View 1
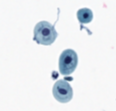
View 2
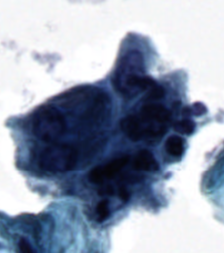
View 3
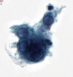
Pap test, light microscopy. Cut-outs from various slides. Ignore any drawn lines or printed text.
View 1: squamous metaplasia
View 2: endocervical cell(s)
View 3: cell(s) infected with herpes simplex virus (HSV)